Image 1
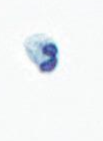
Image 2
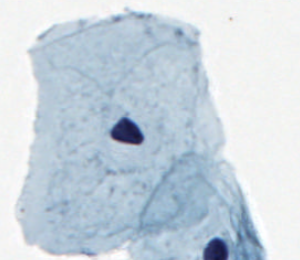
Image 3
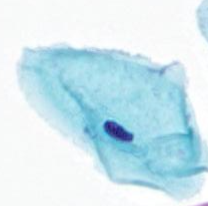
Cervical Pap test under the microscope.
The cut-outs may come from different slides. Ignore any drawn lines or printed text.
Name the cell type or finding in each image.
Image 1: neutrophil(s)
Image 2: intermediate squamous cell(s)
Image 3: superficial squamous cell(s)